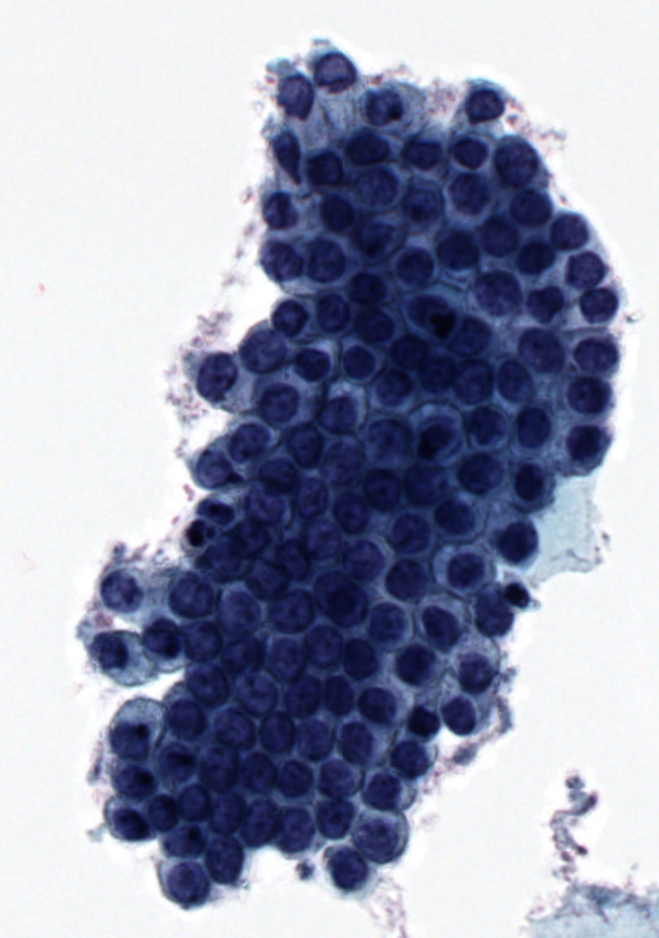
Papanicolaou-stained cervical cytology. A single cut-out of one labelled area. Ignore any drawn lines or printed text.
This shows endocervical cell(s).